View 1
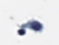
Pap test, light microscopy.
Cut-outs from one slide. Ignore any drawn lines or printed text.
{"finding": "endocervical cell(s)", "category": "normal cellular component"}
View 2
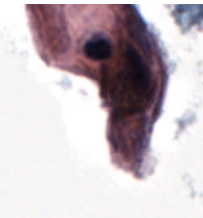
{"finding": "superficial squamous cell(s)", "category": "normal cellular component"}
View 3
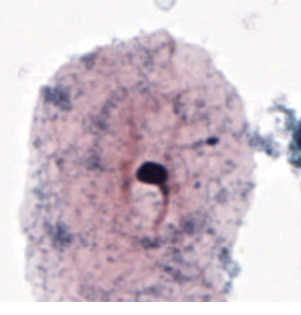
{"finding": "superficial squamous cell(s)", "category": "normal cellular component"}
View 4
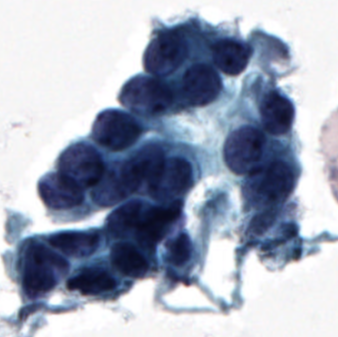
{"finding": "endocervical cell(s)", "category": "normal cellular component"}
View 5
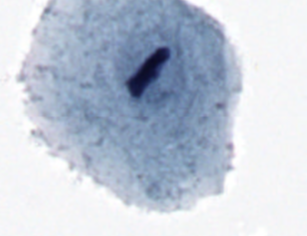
{"finding": "superficial squamous cell(s)", "category": "normal cellular component"}
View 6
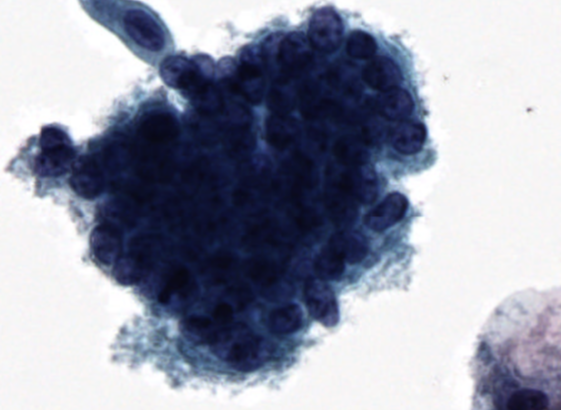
{"finding": "endometrial cells"}
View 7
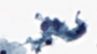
{"finding": "endocervical cell(s)", "category": "normal cellular component"}
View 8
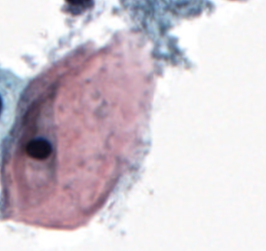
{"finding": "superficial squamous cell(s)", "category": "normal cellular component"}